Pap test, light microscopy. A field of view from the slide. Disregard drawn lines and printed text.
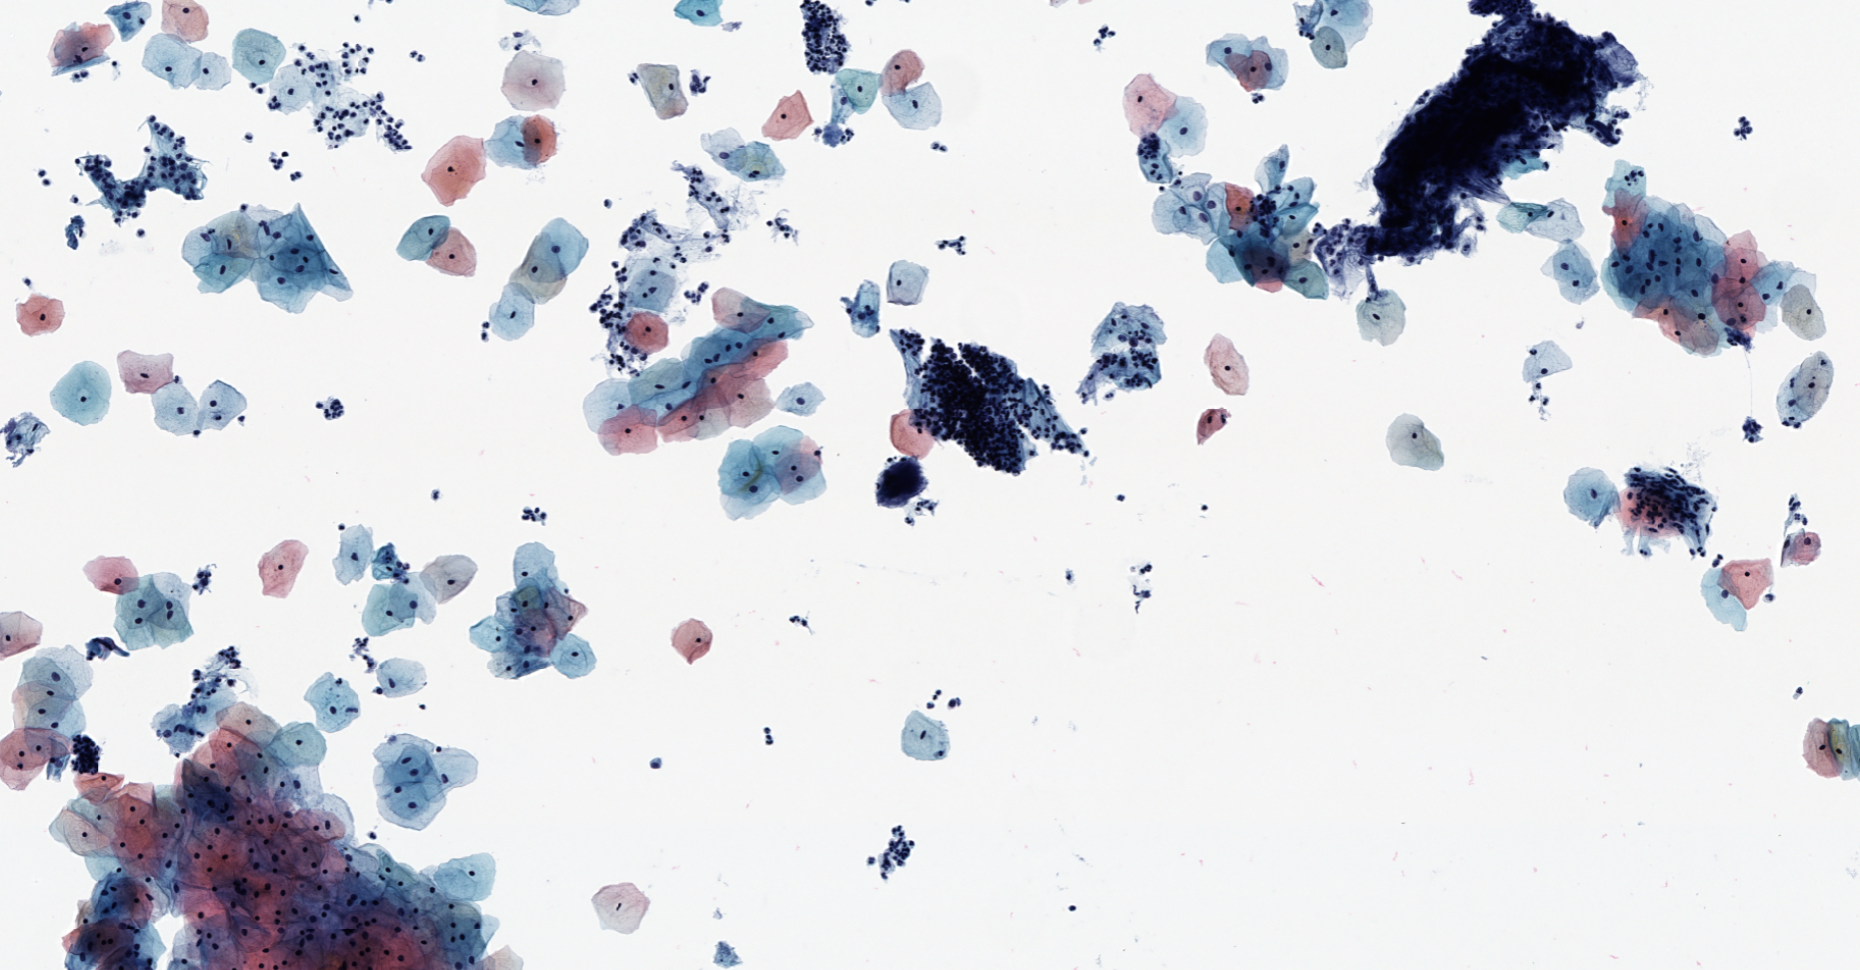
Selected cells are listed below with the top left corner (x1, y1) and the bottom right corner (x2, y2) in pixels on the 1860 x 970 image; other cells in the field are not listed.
1. Actinomyces spp.: x1=835, y1=429, x2=946, y2=552